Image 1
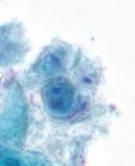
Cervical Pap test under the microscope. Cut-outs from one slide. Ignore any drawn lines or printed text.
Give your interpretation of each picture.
Seen here: Trichomonas vaginalis (category: organism).
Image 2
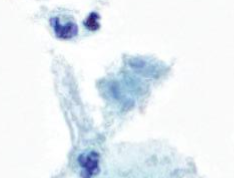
Read as Trichomonas vaginalis.
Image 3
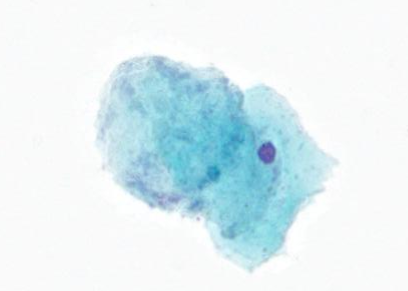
Gardnerella vaginalis.
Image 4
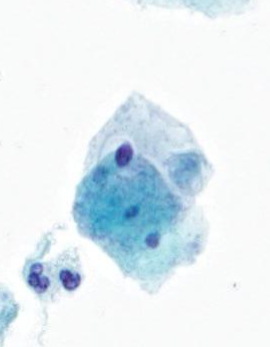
Read as superficial squamous cell(s).
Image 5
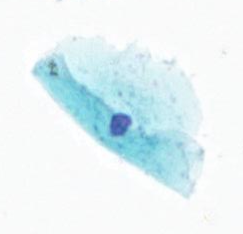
Intermediate squamous cell(s).